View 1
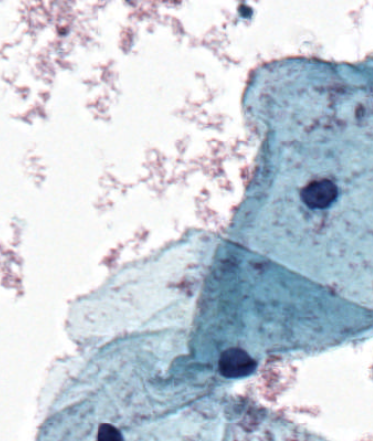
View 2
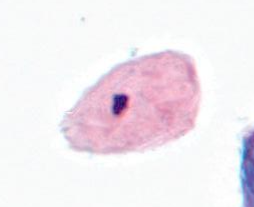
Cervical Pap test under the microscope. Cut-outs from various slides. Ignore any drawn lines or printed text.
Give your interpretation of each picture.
View 1: intermediate squamous cell(s)
View 2: superficial squamous cell(s)